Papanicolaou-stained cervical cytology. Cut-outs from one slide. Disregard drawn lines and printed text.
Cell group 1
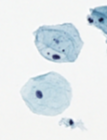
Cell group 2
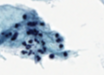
{"cell_group_1": "superficial squamous cell(s)", "cell_group_2": "neutrophil(s)"}